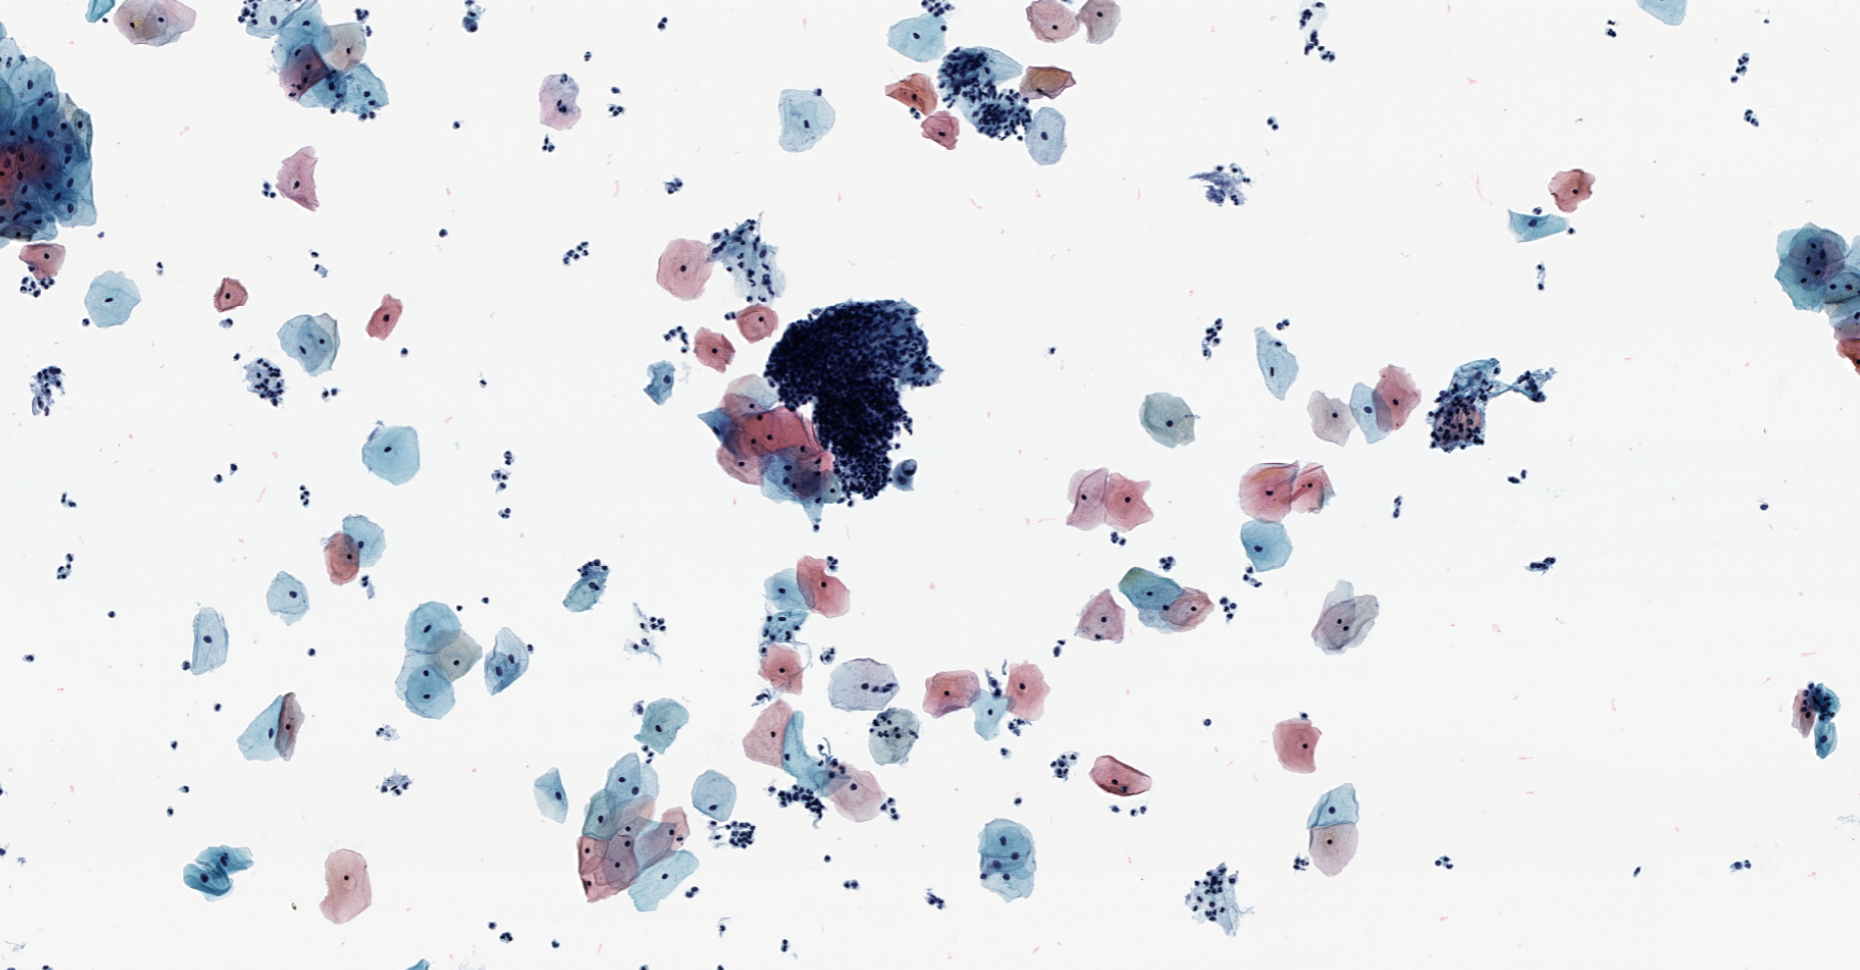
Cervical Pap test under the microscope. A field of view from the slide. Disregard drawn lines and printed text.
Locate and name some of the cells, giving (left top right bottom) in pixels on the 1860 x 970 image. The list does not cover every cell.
Squamous metaplasia at (872 431 940 510)